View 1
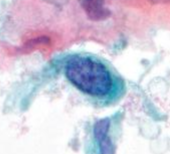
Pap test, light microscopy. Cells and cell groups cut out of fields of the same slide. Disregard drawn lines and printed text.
{"finding": "HSIL", "category": "epithelial cell abnormality, squamous"}
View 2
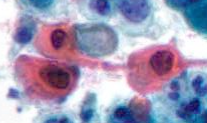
{"finding": "LSIL", "category": "epithelial cell abnormality, squamous"}